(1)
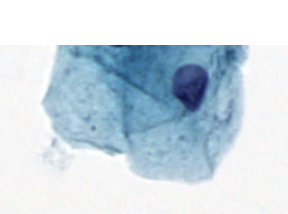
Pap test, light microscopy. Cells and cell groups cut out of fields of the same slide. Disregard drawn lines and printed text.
Seen here: intermediate squamous cell(s) (category: normal cellular component).
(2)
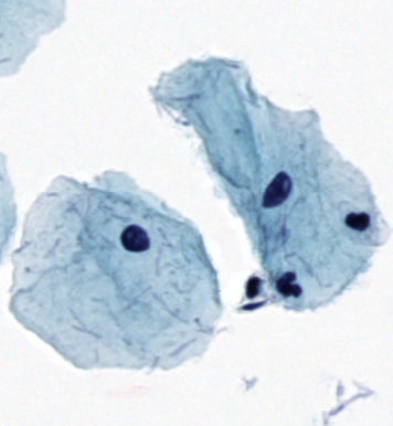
This shows intermediate squamous cell(s).
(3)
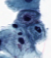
The finding here is atypical squamous cells of undetermined significance (ASC-US).
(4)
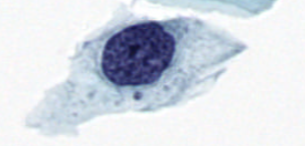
Interpretation: low-grade squamous intraepithelial lesion (LSIL).
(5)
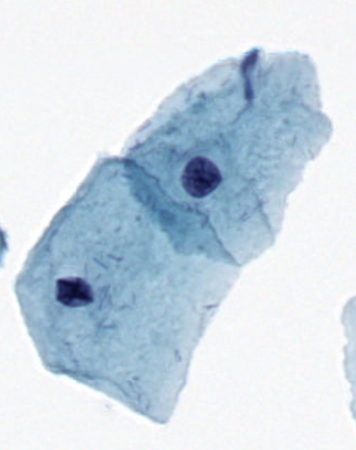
Seen here: intermediate squamous cell(s) (category: normal cellular component).